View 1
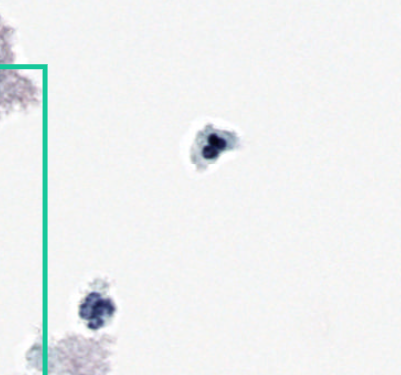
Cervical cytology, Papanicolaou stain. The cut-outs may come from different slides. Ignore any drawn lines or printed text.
Finding: neutrophil(s)
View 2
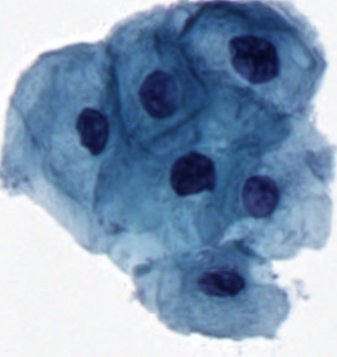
Finding: intermediate squamous cell(s)
Category: normal cellular component
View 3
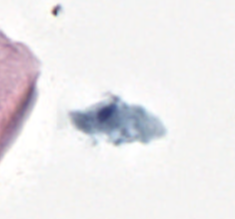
Finding: Trichomonas vaginalis
Category: organism
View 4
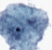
Finding: Gardnerella vaginalis
Category: organism
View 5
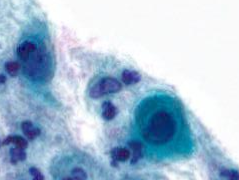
Finding: HSIL
Category: epithelial cell abnormality, squamous
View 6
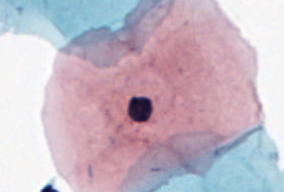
Finding: superficial squamous cell(s)
Category: normal cellular component
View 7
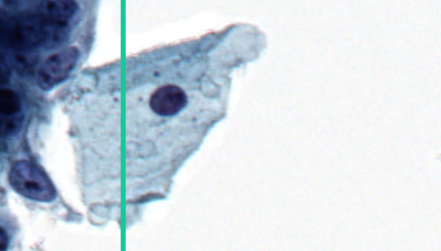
Finding: intermediate squamous cell(s)
Category: normal cellular component
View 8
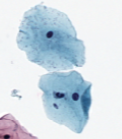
Finding: superficial squamous cell(s)
Category: normal cellular component